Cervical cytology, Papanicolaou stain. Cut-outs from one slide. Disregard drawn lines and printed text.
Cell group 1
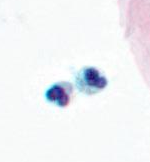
Polymorphonuclear neutrophil(s).
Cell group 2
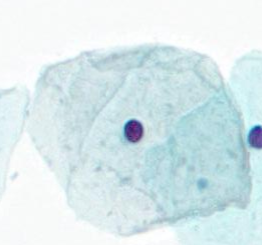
Seen here: superficial squamous cell(s) (category: normal cellular component).
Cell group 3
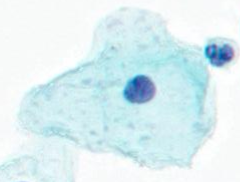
Interpretation: intermediate squamous cell(s).
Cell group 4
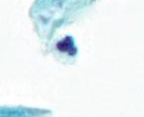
Interpretation: polymorphonuclear neutrophil(s).
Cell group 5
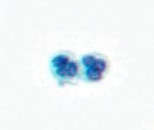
Read as polymorphonuclear neutrophil(s).